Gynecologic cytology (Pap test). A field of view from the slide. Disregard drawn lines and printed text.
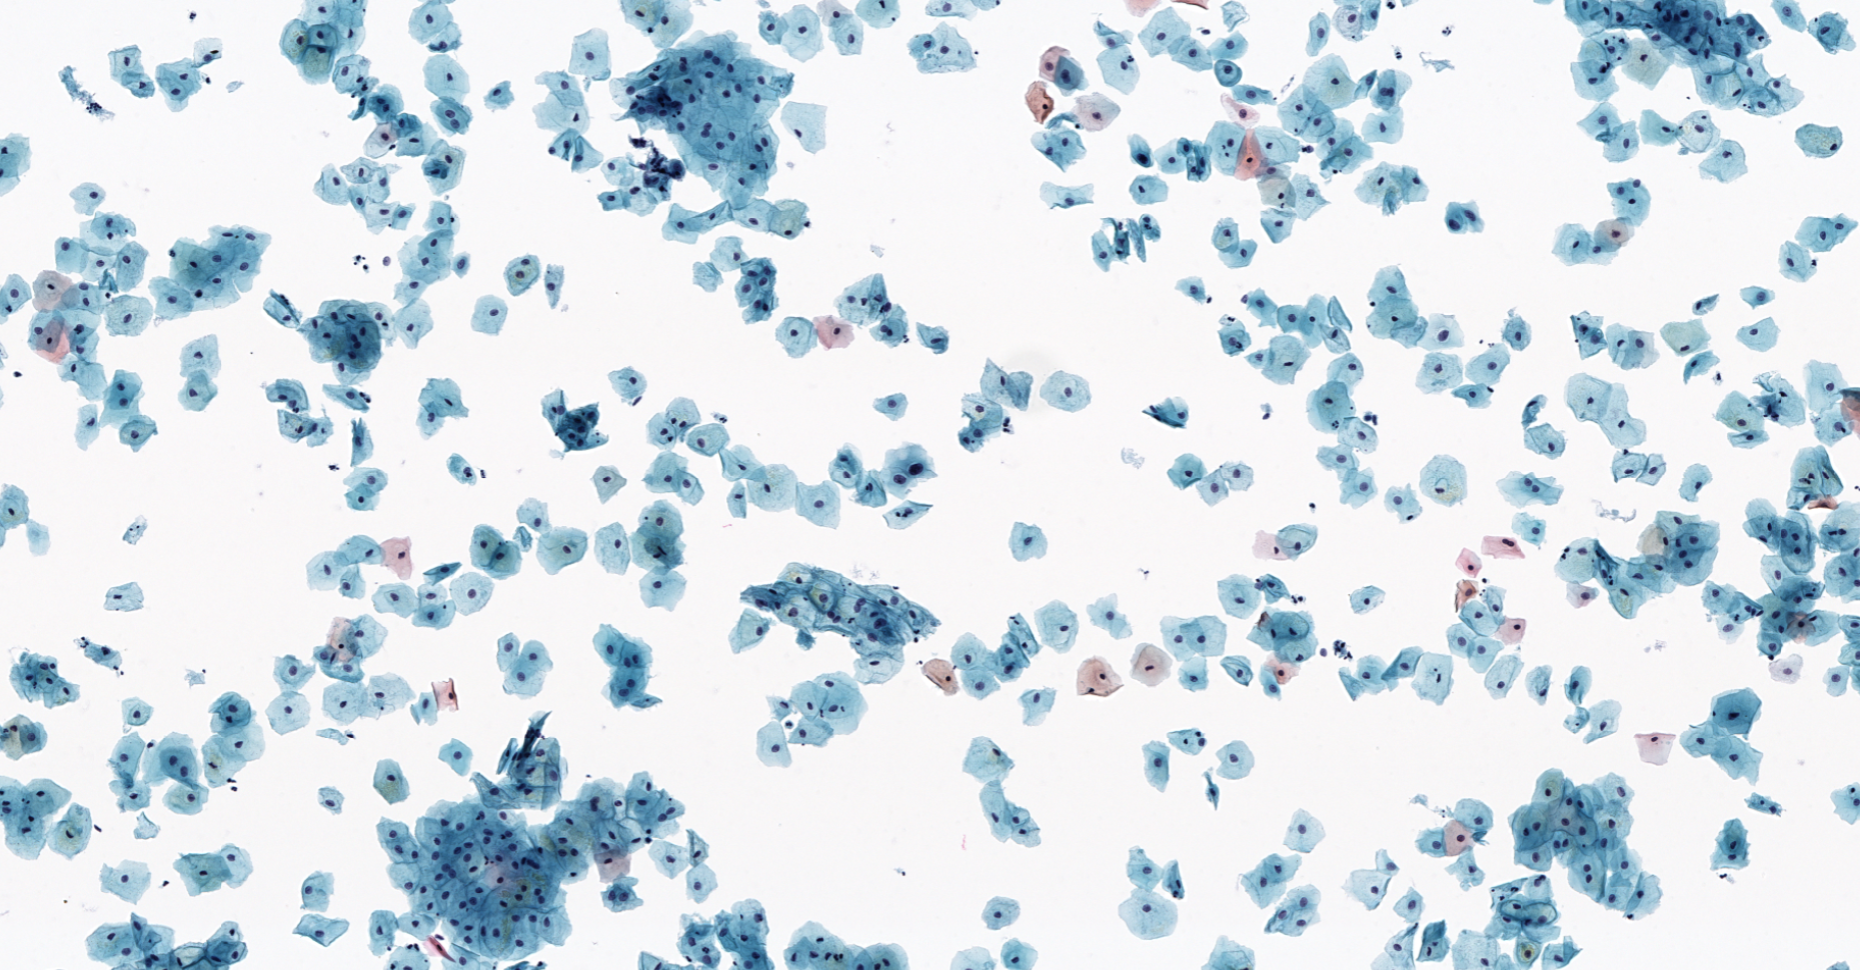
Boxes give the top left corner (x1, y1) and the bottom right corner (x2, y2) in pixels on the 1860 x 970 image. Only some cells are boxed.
1. ASC-US: x1=868, y1=437, x2=967, y2=517